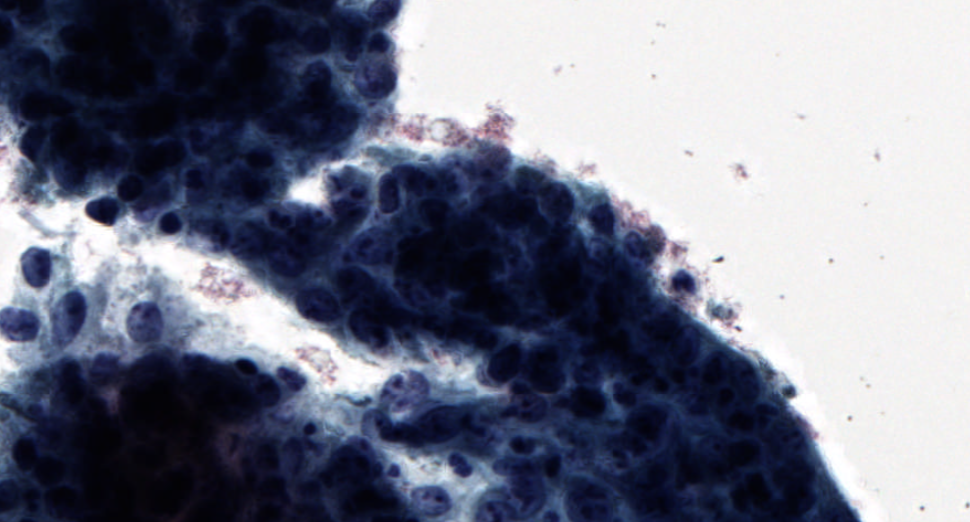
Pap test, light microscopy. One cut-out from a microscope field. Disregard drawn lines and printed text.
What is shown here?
This shows endometrial adenocarcinoma.